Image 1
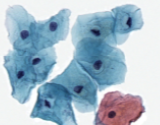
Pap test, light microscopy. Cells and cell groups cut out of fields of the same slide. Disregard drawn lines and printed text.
Intermediate squamous cell(s). Category: normal cellular component.
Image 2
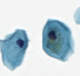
This shows intermediate squamous cell(s).
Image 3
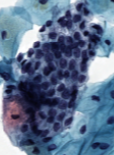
Read as endocervical glandular cell(s).
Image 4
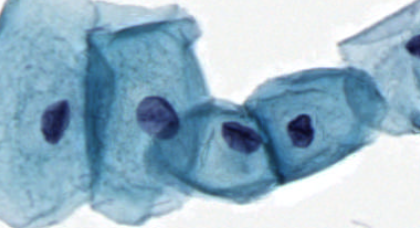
This shows ASC-US.
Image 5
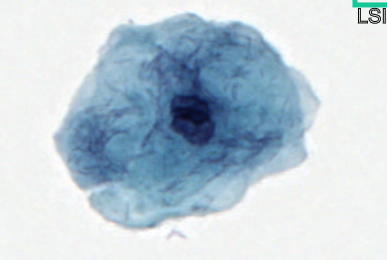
Intermediate squamous cell(s). Category: normal cellular component.
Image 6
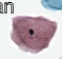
This shows superficial squamous cell(s).